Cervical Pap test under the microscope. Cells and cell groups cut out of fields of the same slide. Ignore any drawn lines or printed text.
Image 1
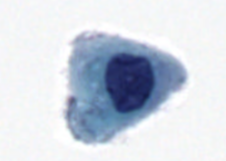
Finding: atypical squamous cells, cannot exclude HSIL (ASC-H)
Category: epithelial cell abnormality, squamous
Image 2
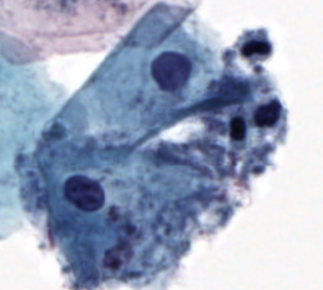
Finding: Gardnerella vaginalis (shift in flora suggestive of bacterial vaginosis)
Category: organism
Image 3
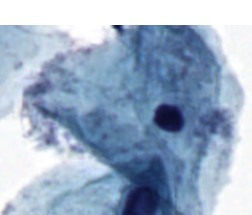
Finding: Gardnerella vaginalis (shift in flora suggestive of bacterial vaginosis)
Category: organism
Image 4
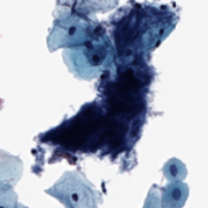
Finding: Gardnerella vaginalis (shift in flora suggestive of bacterial vaginosis)
Category: organism
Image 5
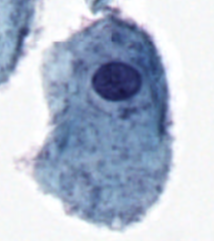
Finding: intermediate squamous cell(s)
Category: normal cellular component
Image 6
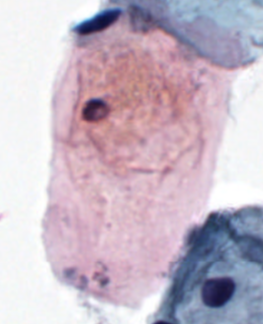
Finding: superficial squamous cell(s)
Category: normal cellular component
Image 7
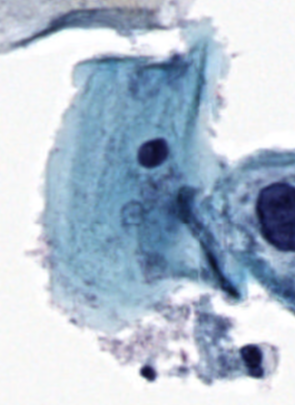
Finding: superficial squamous cell(s)
Category: normal cellular component
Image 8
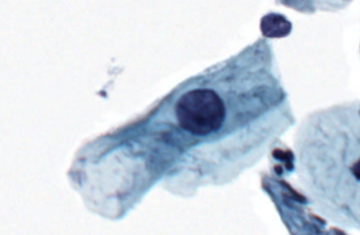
Finding: atypical squamous cells of undetermined significance (ASC-US)
Category: epithelial cell abnormality, squamous